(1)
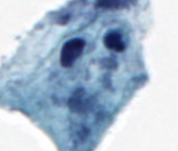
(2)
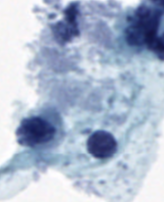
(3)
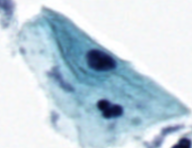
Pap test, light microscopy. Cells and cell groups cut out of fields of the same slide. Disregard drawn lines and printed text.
Image 1: superficial squamous cell(s)
Image 2: intermediate squamous cell(s)
Image 3: superficial squamous cell(s)